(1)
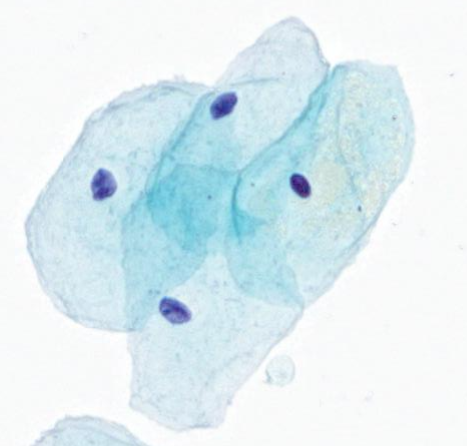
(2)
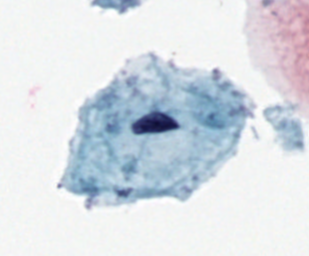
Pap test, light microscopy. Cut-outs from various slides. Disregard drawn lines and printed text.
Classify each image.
Image 1: intermediate squamous cell(s)
Image 2: intermediate squamous cell(s)